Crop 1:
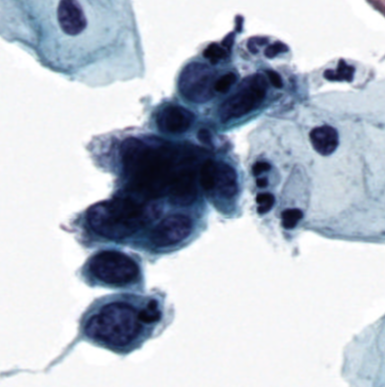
Cervical Pap test under the microscope.
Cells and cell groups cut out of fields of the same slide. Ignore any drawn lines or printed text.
The finding here is high-grade squamous intraepithelial lesion (HSIL).
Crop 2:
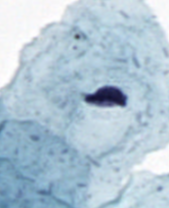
Superficial squamous cell(s). Category: normal cellular component.
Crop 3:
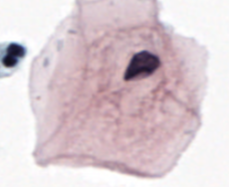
Seen here: superficial squamous cell(s) (category: normal cellular component).
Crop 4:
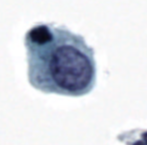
Atypical squamous cells, cannot exclude HSIL (ASC-H).
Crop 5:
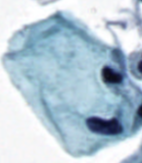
Superficial squamous cell(s). Category: normal cellular component.